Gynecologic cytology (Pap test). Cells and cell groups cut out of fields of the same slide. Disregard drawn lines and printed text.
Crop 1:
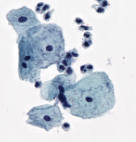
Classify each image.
This shows intermediate squamous cell(s).
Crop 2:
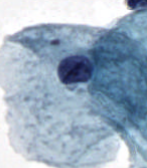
Read as intermediate squamous cell(s).
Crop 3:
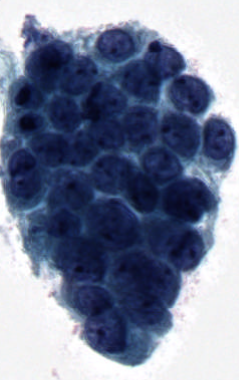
This shows endometrial cells.
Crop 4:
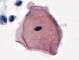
Read as superficial squamous cell(s).
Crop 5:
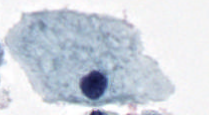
Interpretation: intermediate squamous cell(s).
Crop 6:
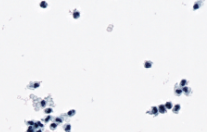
The finding here is neutrophil(s).